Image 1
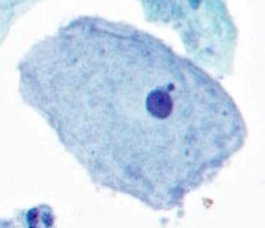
Cervical cytology, Papanicolaou stain.
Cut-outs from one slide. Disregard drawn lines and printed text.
The finding here is shift in flora suggestive of bacterial vaginosis.
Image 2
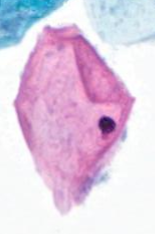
Read as superficial squamous cell(s).
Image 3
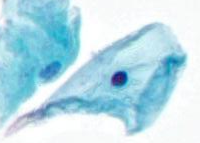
Seen here: intermediate squamous cell(s) (category: normal cellular component).
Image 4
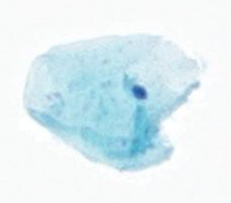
This shows superficial squamous cell(s).
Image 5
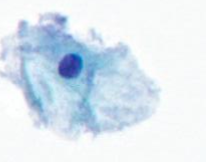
Read as shift in flora suggestive of bacterial vaginosis.
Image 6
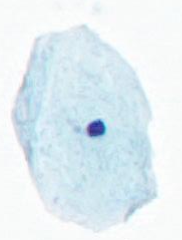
The finding here is intermediate squamous cell(s).
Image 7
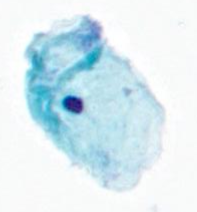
Intermediate squamous cell(s). Category: normal cellular component.
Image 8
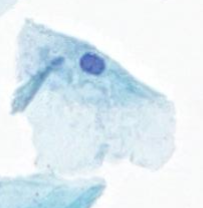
This shows intermediate squamous cell(s).